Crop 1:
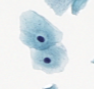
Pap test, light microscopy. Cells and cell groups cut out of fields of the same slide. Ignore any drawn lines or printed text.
Superficial squamous cell(s). Category: normal cellular component.
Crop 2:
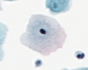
This shows superficial squamous cell(s).